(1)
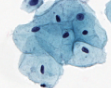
Cervical cytology, Papanicolaou stain.
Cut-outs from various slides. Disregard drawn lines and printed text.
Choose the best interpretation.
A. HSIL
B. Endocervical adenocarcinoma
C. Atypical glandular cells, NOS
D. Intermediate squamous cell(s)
D. Intermediate squamous cell(s)
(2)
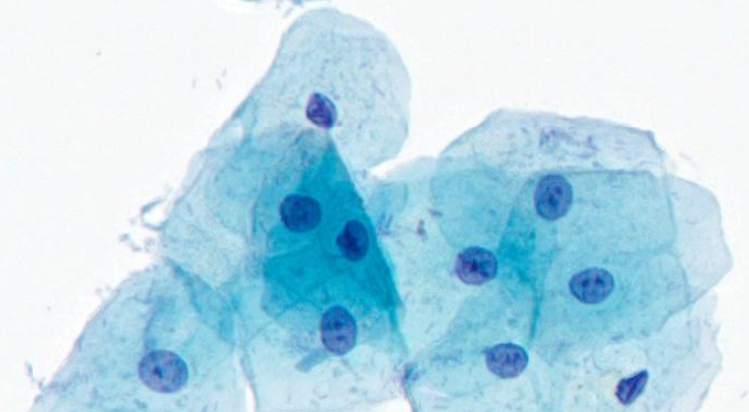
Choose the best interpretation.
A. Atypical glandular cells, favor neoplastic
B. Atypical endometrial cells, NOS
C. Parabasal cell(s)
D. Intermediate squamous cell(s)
D. Intermediate squamous cell(s)